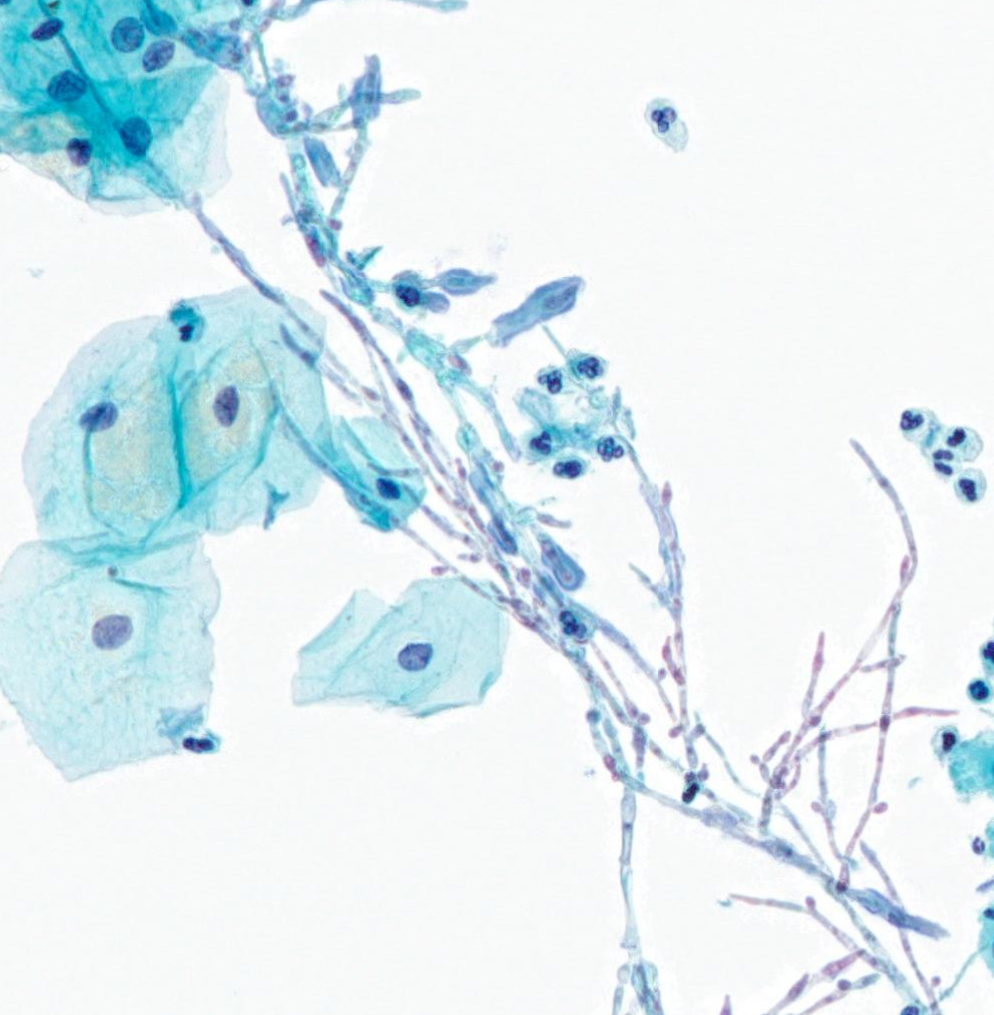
Pap test, light microscopy.
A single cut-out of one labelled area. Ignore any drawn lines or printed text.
Interpretation: fungal organisms morphologically consistent with Candida spp.